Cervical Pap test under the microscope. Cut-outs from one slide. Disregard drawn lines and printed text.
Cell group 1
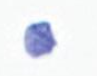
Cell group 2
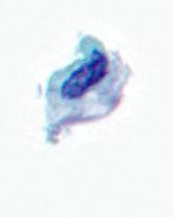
Cell group 1: lymphocyte(s)
Cell group 2: squamous metaplasia